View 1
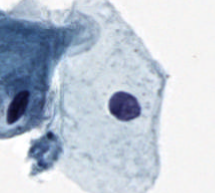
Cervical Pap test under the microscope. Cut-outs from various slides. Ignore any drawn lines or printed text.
Seen here: intermediate squamous cell(s) (category: normal cellular component).
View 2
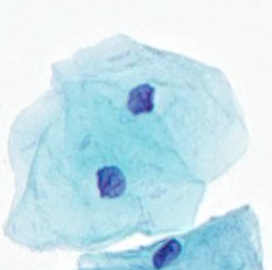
Interpretation: intermediate squamous cell(s).
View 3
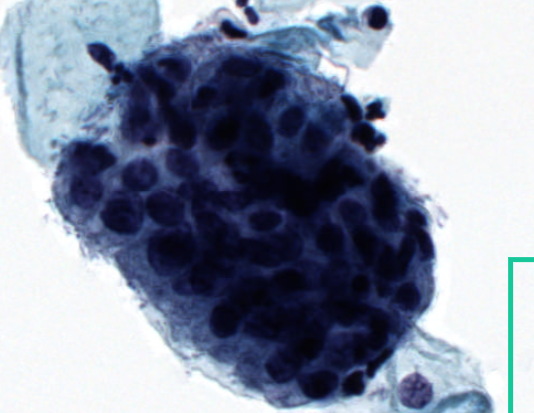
The finding here is ASC-US.